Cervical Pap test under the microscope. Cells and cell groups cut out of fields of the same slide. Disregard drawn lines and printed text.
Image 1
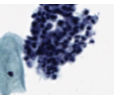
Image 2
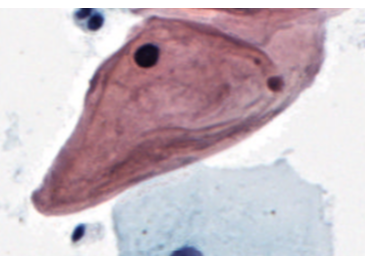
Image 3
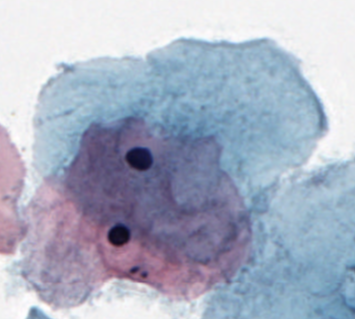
{"image_1": "endocervical cell(s)", "image_2": "superficial squamous cell(s)", "image_3": "superficial squamous cell(s)"}